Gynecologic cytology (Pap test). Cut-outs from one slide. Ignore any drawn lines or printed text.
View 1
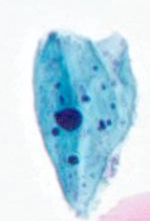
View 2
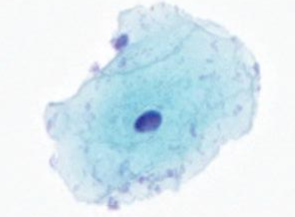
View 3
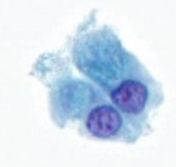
View 1: superficial squamous cell(s)
View 2: intermediate squamous cell(s)
View 3: endocervical cell(s)